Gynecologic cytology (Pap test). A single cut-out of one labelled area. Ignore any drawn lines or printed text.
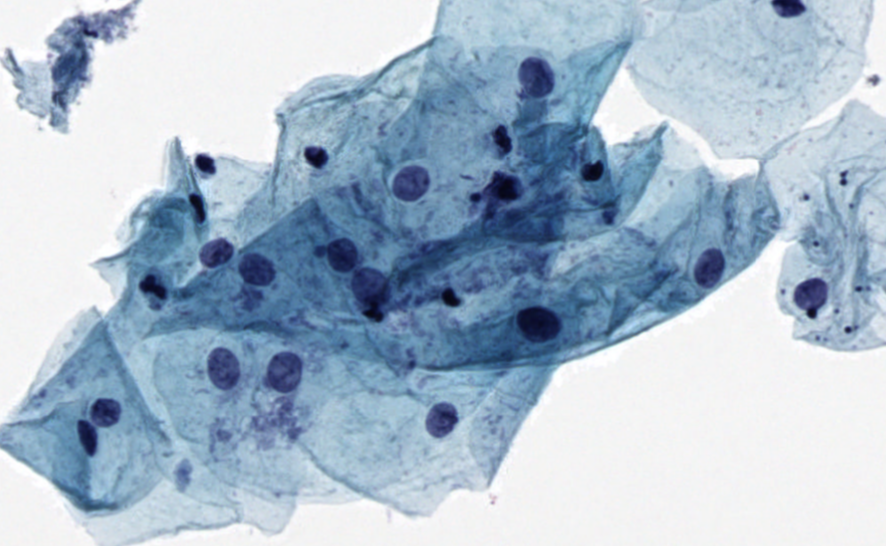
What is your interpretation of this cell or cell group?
Intermediate squamous cell(s).